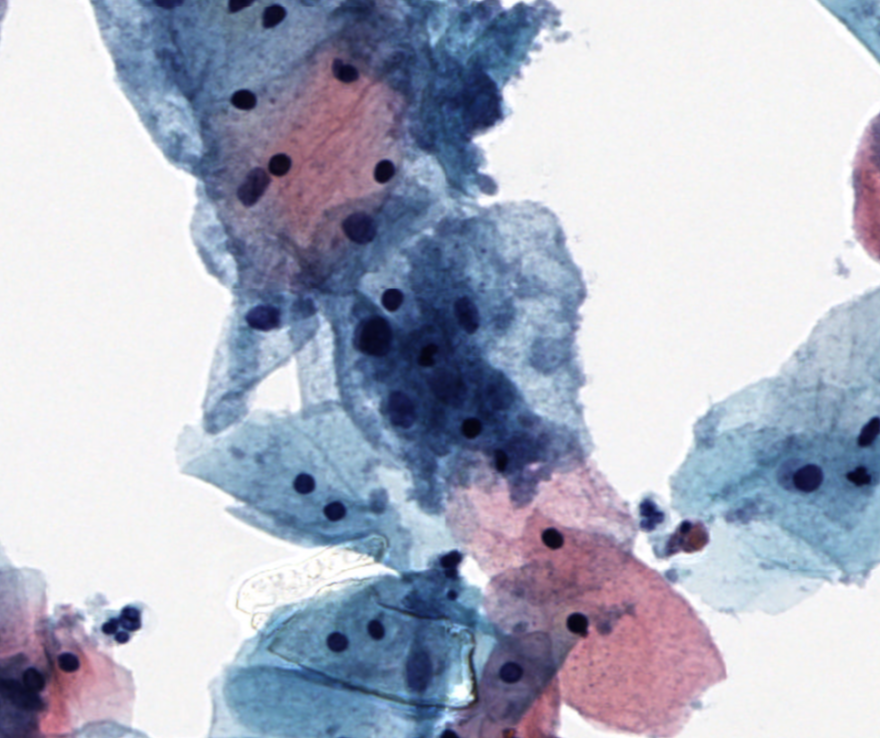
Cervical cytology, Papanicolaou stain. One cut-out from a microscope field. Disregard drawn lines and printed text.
Shift in flora suggestive of bacterial vaginosis.